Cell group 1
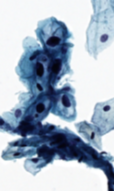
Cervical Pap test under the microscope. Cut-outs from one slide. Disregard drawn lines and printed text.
Seen here: low-grade squamous intraepithelial lesion (LSIL) (category: epithelial cell abnormality, squamous).
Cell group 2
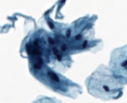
This shows atypical squamous cells of undetermined significance (ASC-US).
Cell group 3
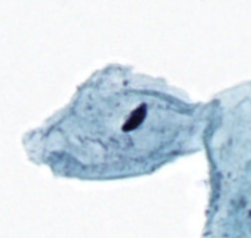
This shows superficial squamous cell(s).
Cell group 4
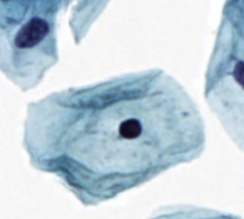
Read as superficial squamous cell(s).
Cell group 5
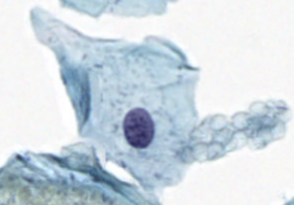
The finding here is intermediate squamous cell(s).